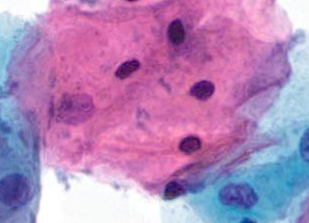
Pap test, light microscopy.
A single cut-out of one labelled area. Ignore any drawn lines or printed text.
{"finding": "superficial squamous cell(s)", "category": "normal cellular component"}